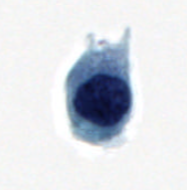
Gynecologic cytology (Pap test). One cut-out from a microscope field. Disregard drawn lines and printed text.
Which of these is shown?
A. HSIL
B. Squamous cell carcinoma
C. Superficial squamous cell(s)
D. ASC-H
D. ASC-H